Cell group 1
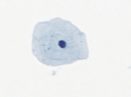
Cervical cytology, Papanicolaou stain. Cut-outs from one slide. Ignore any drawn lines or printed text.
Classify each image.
The finding here is superficial squamous cell(s).
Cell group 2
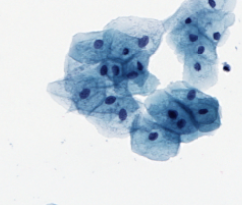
Interpretation: intermediate squamous cell(s).
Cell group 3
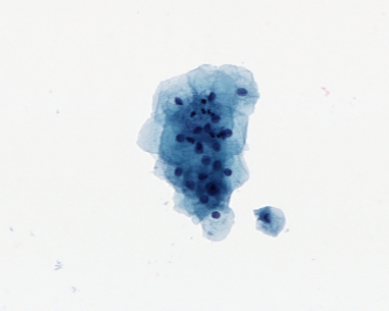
The finding here is intermediate squamous cell(s).